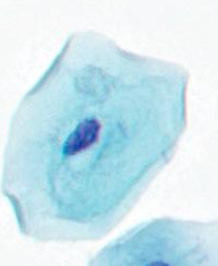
Cervical cytology, Papanicolaou stain.
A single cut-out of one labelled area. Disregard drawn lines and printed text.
Finding: superficial squamous cell(s)
Category: normal cellular component